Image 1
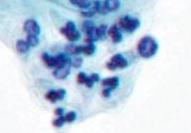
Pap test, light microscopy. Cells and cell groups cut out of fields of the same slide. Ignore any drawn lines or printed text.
The finding here is polymorphonuclear neutrophil(s).
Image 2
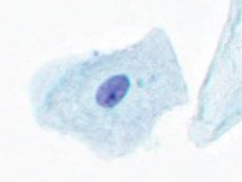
Intermediate squamous cell(s).
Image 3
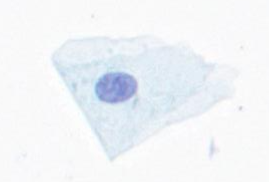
Seen here: intermediate squamous cell(s) (category: normal cellular component).
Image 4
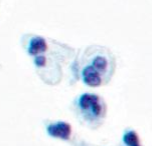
This shows polymorphonuclear neutrophil(s).